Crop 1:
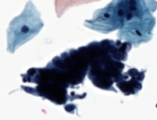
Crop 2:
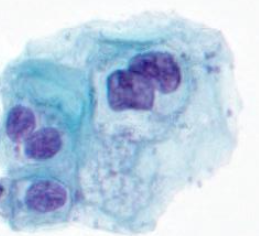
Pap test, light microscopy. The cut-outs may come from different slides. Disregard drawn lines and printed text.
Crop 1: atypical glandular cells, favor neoplastic (AGC-FN)
Crop 2: LSIL